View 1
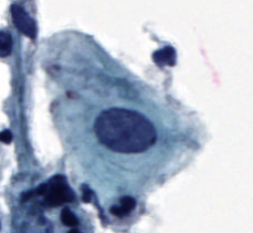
Gynecologic cytology (Pap test).
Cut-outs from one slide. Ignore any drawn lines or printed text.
Finding: atypical squamous cells of undetermined significance (ASC-US)
Category: epithelial cell abnormality, squamous
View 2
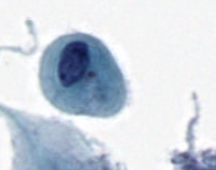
Finding: atypical squamous cells, cannot exclude HSIL (ASC-H)
Category: epithelial cell abnormality, squamous
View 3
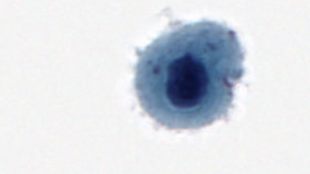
Finding: atypical squamous cells of undetermined significance (ASC-US)
Category: epithelial cell abnormality, squamous
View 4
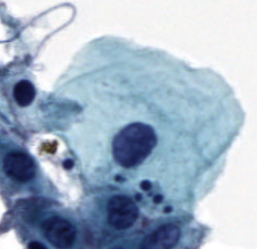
Finding: atypical squamous cells of undetermined significance (ASC-US)
Category: epithelial cell abnormality, squamous